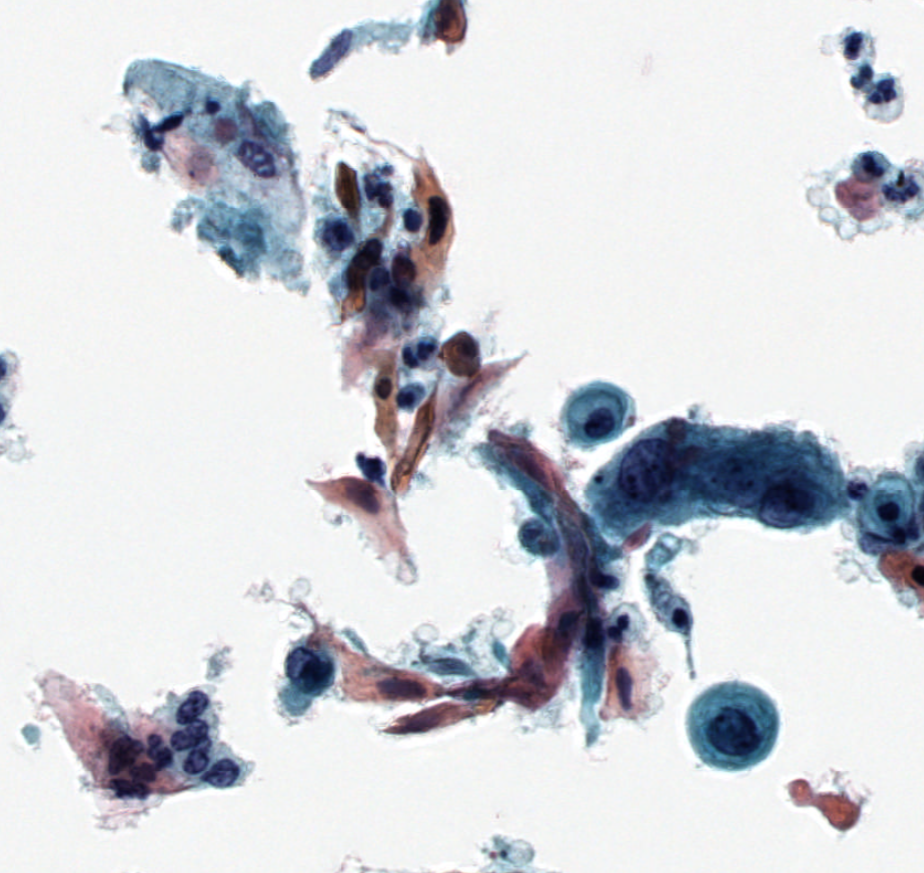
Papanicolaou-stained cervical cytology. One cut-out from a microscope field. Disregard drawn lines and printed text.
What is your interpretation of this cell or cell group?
The finding here is squamous cell carcinoma.